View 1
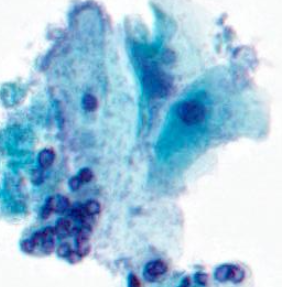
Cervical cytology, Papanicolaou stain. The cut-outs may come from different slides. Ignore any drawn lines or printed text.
Gardnerella vaginalis (shift in flora suggestive of bacterial vaginosis). Category: organism.
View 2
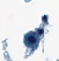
Parabasal cell(s).
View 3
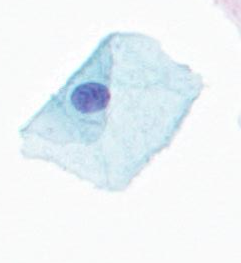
Intermediate squamous cell(s). Category: normal cellular component.
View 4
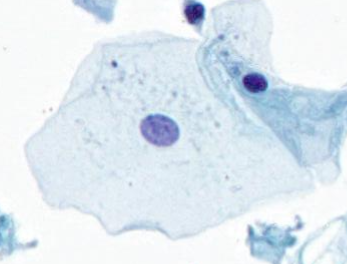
Seen here: intermediate squamous cell(s) (category: normal cellular component).
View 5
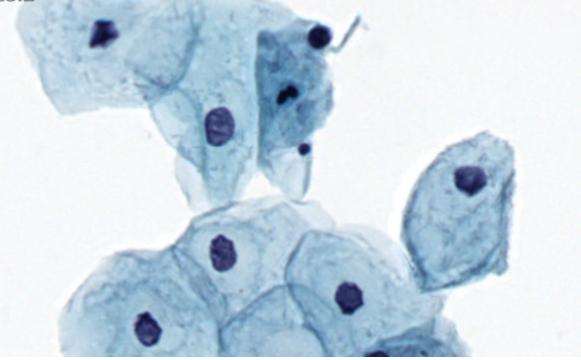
Seen here: intermediate squamous cell(s) (category: normal cellular component).